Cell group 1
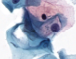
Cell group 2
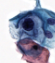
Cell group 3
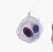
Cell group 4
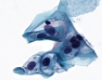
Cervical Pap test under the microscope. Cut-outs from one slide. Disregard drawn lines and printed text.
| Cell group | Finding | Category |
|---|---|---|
| 1 | LSIL | epithelial cell abnormality, squamous |
| 2 | LSIL | epithelial cell abnormality, squamous |
| 3 | LSIL | epithelial cell abnormality, squamous |
| 4 | LSIL | epithelial cell abnormality, squamous |